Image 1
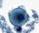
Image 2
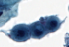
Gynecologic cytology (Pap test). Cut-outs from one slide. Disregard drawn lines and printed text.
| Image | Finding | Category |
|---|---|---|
| 1 | parabasal cell(s) | normal cellular component |
| 2 | squamous metaplasia | non-neoplastic finding |